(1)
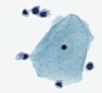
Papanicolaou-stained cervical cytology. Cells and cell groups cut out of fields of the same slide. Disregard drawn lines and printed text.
The finding here is superficial squamous cell(s).
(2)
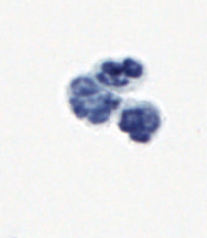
Interpretation: polymorphonuclear neutrophil(s).
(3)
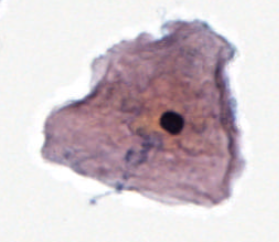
Superficial squamous cell(s). Category: normal cellular component.
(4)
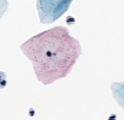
Read as superficial squamous cell(s).
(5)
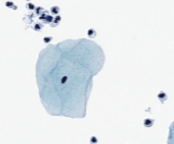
This shows superficial squamous cell(s).
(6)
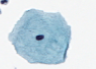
Superficial squamous cell(s). Category: normal cellular component.